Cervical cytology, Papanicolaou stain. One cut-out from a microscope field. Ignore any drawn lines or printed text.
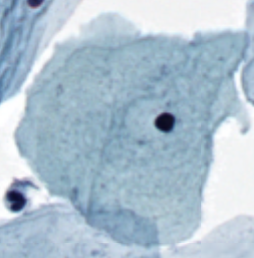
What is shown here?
Interpretation: intermediate squamous cell(s).